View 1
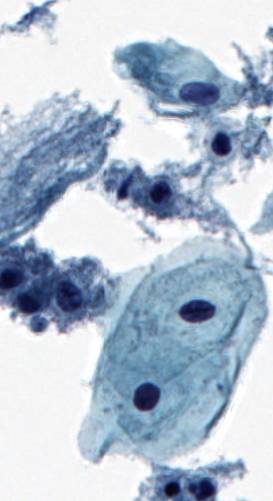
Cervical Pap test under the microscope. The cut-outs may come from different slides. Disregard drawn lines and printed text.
This shows intermediate squamous cell(s).
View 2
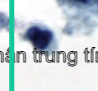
This shows polymorphonuclear neutrophil(s).
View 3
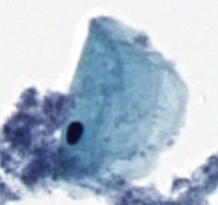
Seen here: superficial squamous cell(s) (category: normal cellular component).
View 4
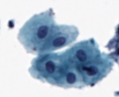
Squamous metaplasia.
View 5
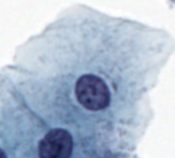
Read as intermediate squamous cell(s).